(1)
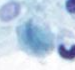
Cervical Pap test under the microscope.
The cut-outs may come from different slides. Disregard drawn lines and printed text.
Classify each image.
This shows Trichomonas vaginalis.
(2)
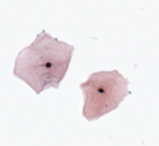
Superficial squamous cell(s).
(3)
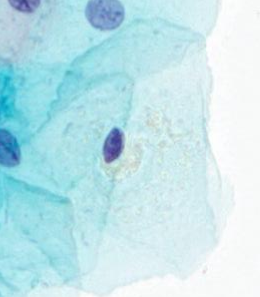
Superficial squamous cell(s).
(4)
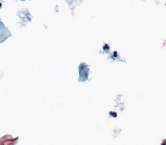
Interpretation: Trichomonas vaginalis.
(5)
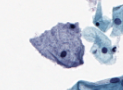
This shows Gardnerella vaginalis (shift in flora suggestive of bacterial vaginosis).
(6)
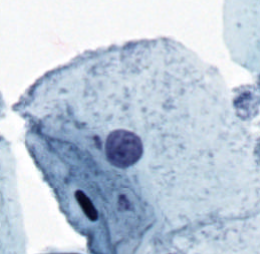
This shows intermediate squamous cell(s).
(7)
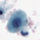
Seen here: parabasal cell(s) (category: normal cellular component).
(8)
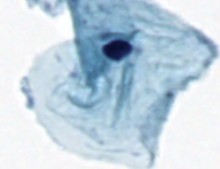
Interpretation: superficial squamous cell(s).